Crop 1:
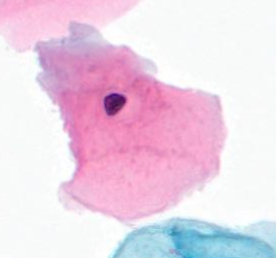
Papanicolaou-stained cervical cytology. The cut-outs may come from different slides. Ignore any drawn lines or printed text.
{"finding": "superficial squamous cell(s)", "category": "normal cellular component"}
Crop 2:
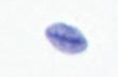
{"finding": "lymphocyte(s)"}
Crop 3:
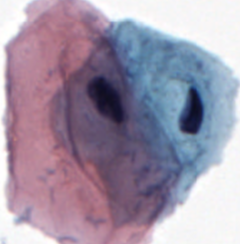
{"finding": "superficial squamous cell(s)", "category": "normal cellular component"}